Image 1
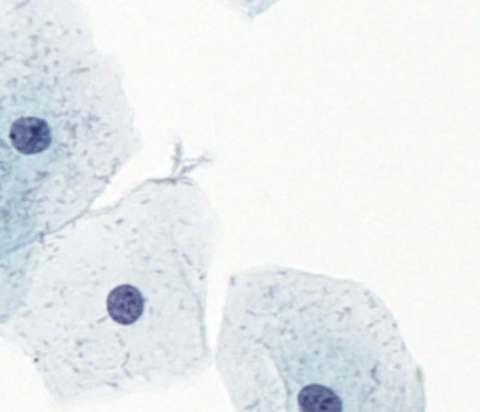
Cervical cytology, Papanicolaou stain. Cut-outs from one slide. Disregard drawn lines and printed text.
Read as intermediate squamous cell(s).
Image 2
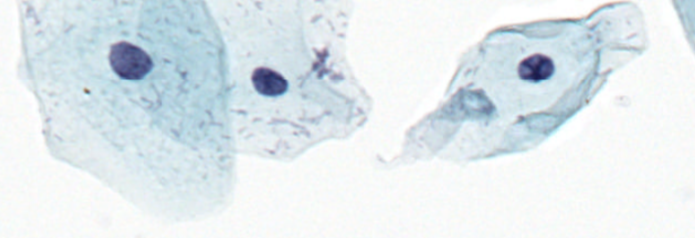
Intermediate squamous cell(s).
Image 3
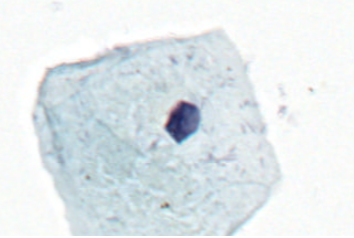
Seen here: intermediate squamous cell(s) (category: normal cellular component).
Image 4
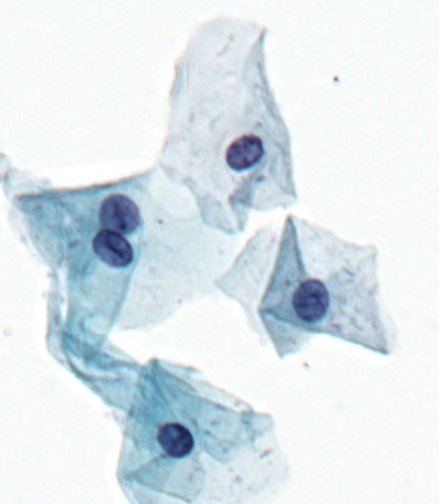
Interpretation: intermediate squamous cell(s).